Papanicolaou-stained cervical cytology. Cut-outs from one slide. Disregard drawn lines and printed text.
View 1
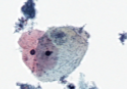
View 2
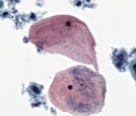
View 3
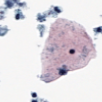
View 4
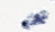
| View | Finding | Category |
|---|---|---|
| 1 | superficial squamous cell(s) | normal cellular component |
| 2 | superficial squamous cell(s) | normal cellular component |
| 3 | superficial squamous cell(s) | normal cellular component |
| 4 | polymorphonuclear neutrophil(s) | - |